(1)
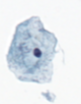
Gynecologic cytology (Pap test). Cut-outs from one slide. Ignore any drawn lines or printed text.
Finding: intermediate squamous cell(s)
Category: normal cellular component
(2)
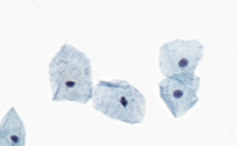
Finding: intermediate squamous cell(s)
Category: normal cellular component
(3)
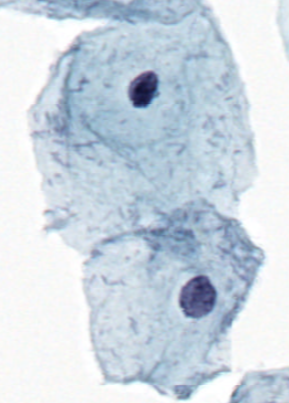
Finding: intermediate squamous cell(s)
Category: normal cellular component
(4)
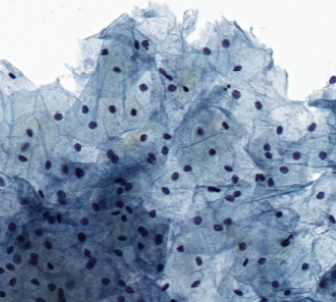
Finding: intermediate squamous cell(s)
Category: normal cellular component